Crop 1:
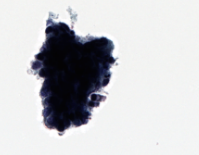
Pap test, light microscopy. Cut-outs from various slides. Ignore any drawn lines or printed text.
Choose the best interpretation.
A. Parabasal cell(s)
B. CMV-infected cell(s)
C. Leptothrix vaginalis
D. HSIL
D. HSIL
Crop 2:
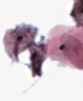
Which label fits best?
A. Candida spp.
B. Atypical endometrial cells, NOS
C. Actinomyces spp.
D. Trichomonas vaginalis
A. Candida spp.